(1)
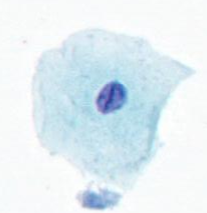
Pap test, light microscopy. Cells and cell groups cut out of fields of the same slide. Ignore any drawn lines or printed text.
This shows intermediate squamous cell(s).
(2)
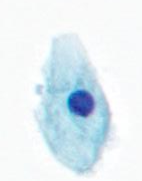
Intermediate squamous cell(s). Category: normal cellular component.
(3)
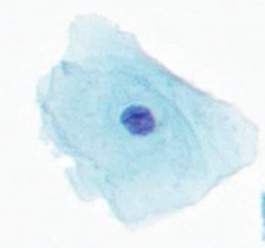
The finding here is intermediate squamous cell(s).
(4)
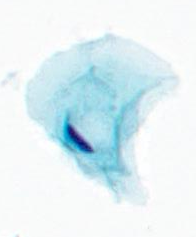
Superficial squamous cell(s). Category: normal cellular component.